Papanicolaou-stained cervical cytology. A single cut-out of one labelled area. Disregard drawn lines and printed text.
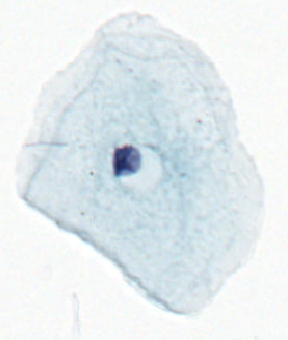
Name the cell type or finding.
This shows intermediate squamous cell(s).